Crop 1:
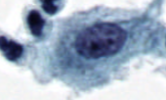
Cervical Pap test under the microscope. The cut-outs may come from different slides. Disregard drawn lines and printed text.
{"finding": "parabasal cell(s)", "category": "normal cellular component"}
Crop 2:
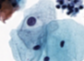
{"finding": "LSIL", "category": "epithelial cell abnormality, squamous"}